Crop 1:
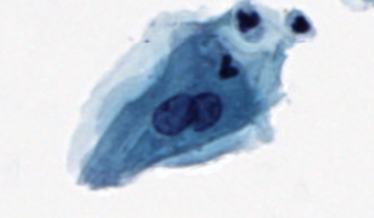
Papanicolaou-stained cervical cytology.
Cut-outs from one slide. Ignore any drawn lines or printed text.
Intermediate squamous cell(s).
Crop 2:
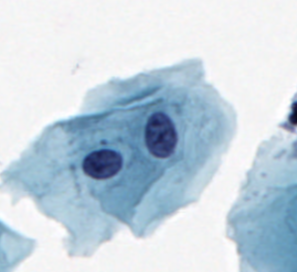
Seen here: intermediate squamous cell(s) (category: normal cellular component).
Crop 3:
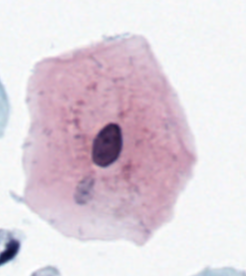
Intermediate squamous cell(s).
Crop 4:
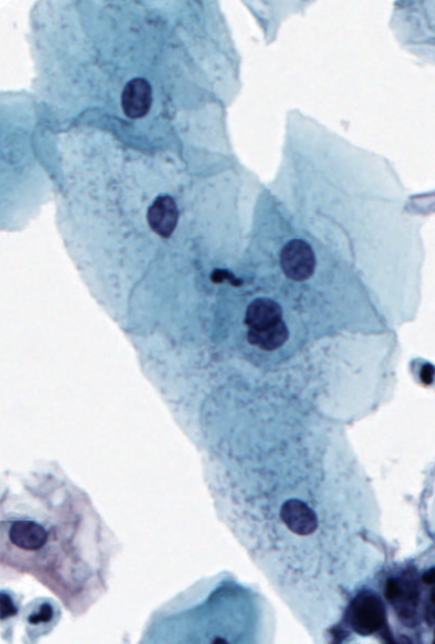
Intermediate squamous cell(s). Category: normal cellular component.
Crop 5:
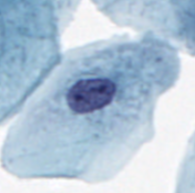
Interpretation: intermediate squamous cell(s).
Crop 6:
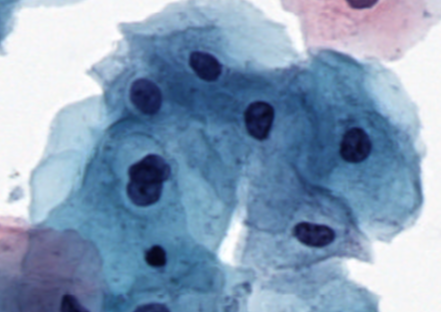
This shows intermediate squamous cell(s).